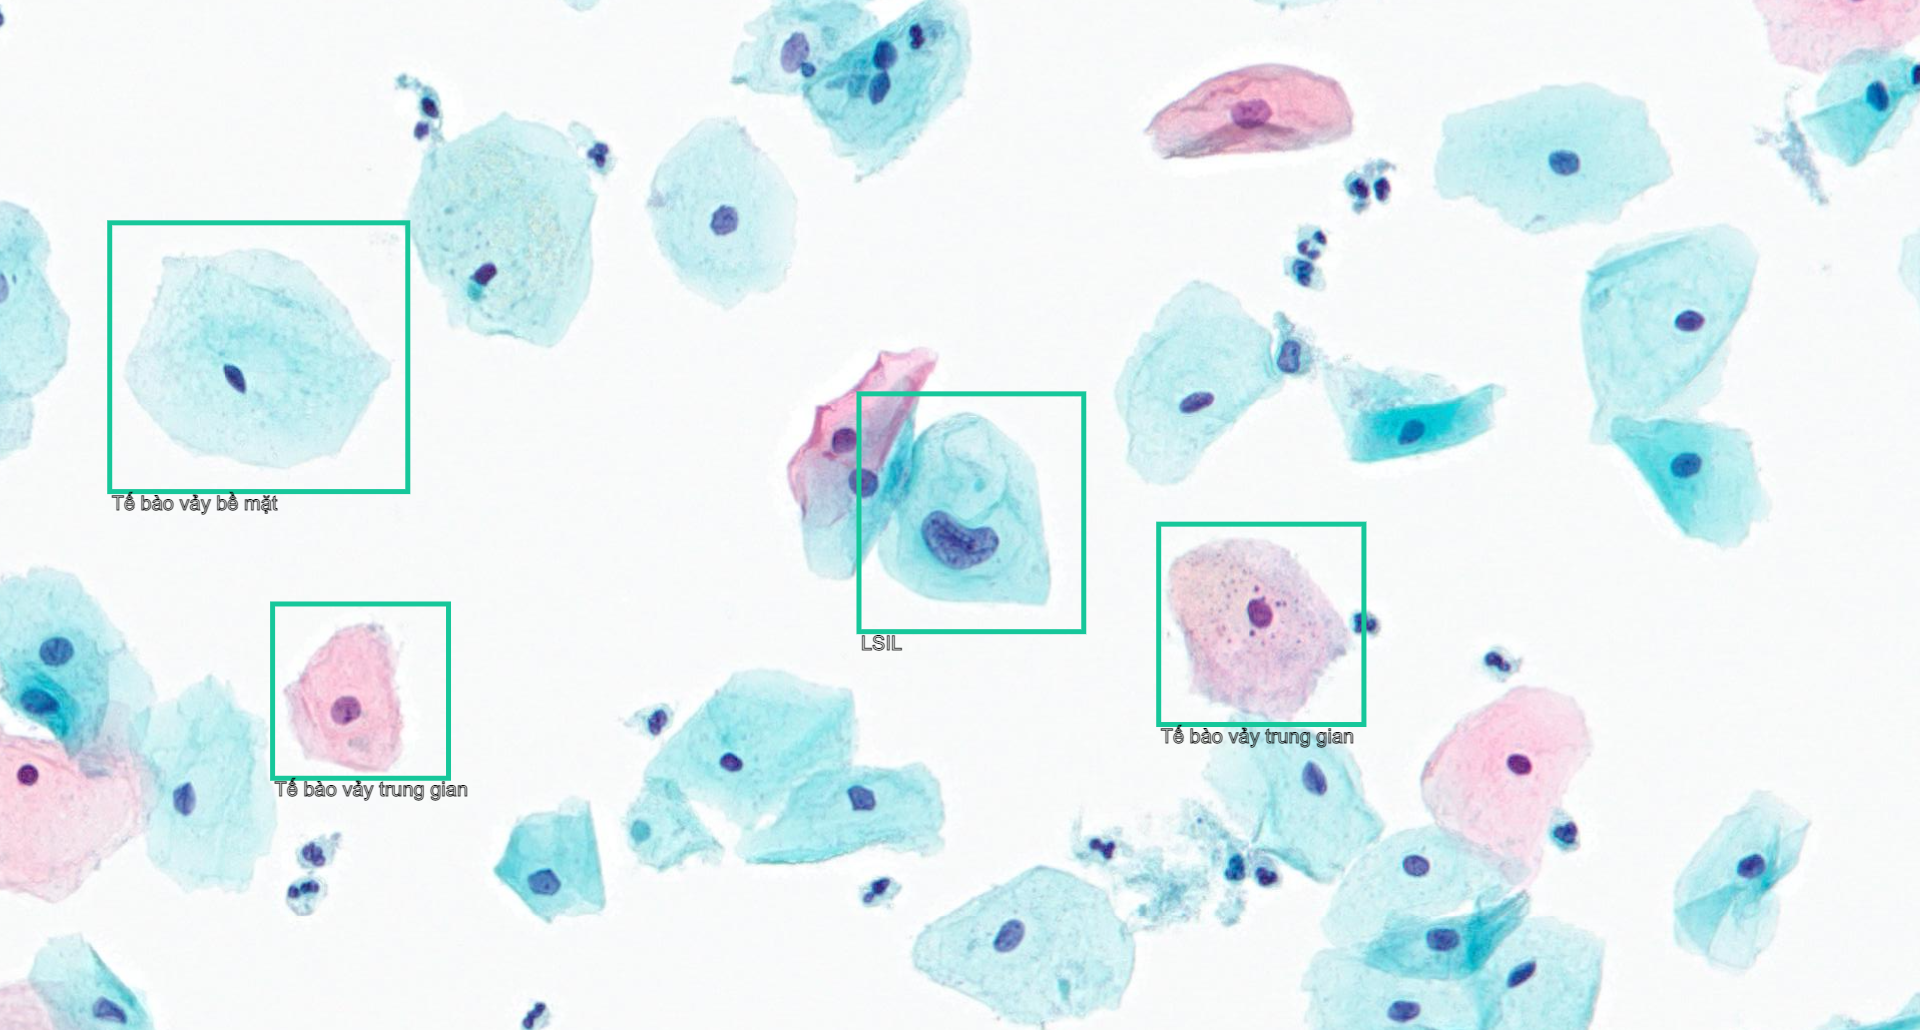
Pap test, light microscopy.
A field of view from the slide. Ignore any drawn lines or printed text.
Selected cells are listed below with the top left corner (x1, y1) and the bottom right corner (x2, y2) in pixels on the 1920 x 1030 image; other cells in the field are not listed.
Superficial squamous cell(s) at x1=110, y1=223, x2=408, y2=492
Keratotic change at x1=273, y1=604, x2=449, y2=778
Intermediate squamous cell(s) at x1=618, y1=101, x2=810, y2=317
LSIL at x1=859, y1=394, x2=1084, y2=632
Superficial squamous cell(s) at x1=1159, y1=524, x2=1364, y2=725